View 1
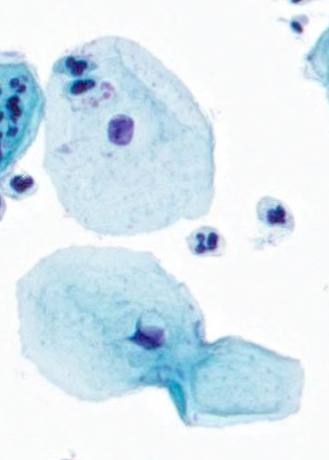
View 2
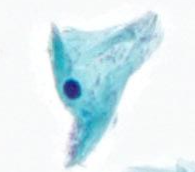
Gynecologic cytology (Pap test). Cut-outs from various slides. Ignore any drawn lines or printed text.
View 1: intermediate squamous cell(s)
View 2: superficial squamous cell(s)